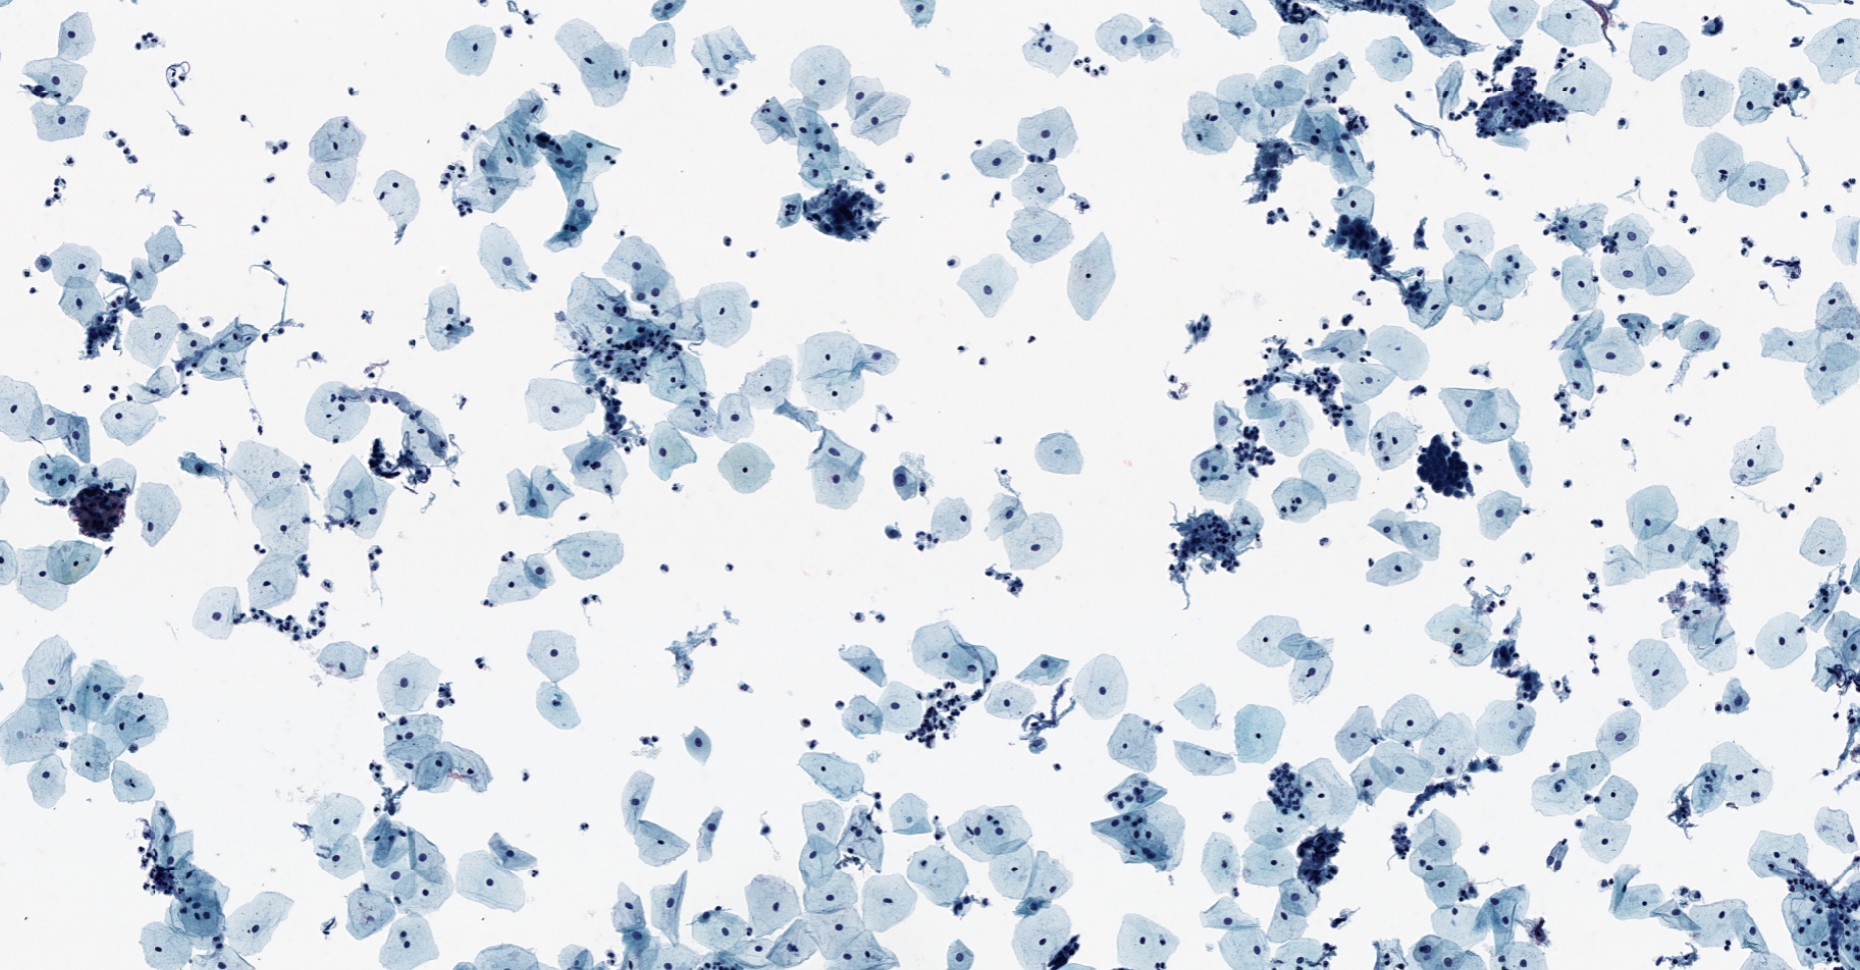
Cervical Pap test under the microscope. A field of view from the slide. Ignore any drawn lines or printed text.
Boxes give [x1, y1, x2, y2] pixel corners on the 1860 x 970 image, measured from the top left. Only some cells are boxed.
Neutrophil(s) at [243, 603, 330, 649]
Neutrophil(s) at [644, 544, 758, 598]
Neutrophil(s) at [804, 175, 903, 243]
Neutrophil(s) at [910, 686, 979, 757]
Neutrophil(s) at [1154, 500, 1246, 589]
Endocervical glandular cell(s) at [1404, 432, 1485, 512]
Neutrophil(s) at [1659, 185, 1728, 261]